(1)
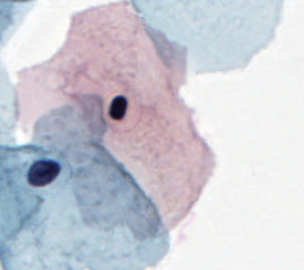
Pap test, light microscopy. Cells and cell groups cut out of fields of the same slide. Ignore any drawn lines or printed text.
The finding here is superficial squamous cell(s).
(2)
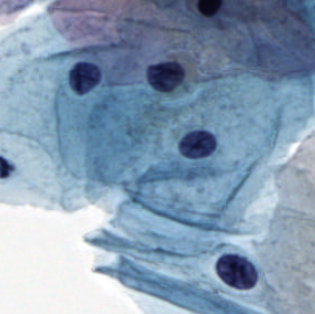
This shows intermediate squamous cell(s).
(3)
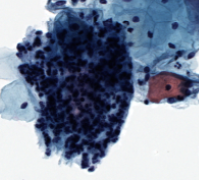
Neutrophil(s).
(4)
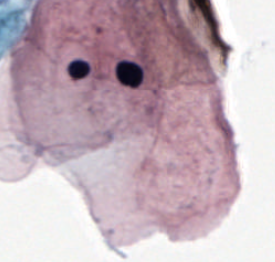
Superficial squamous cell(s).
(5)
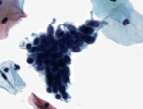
This shows endocervical cell(s).
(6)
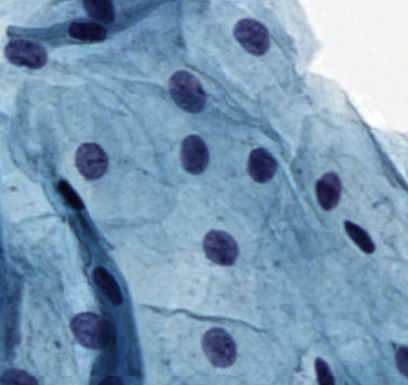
This shows intermediate squamous cell(s).